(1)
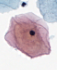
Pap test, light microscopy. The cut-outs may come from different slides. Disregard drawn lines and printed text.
Interpretation: superficial squamous cell(s).
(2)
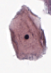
Seen here: superficial squamous cell(s) (category: normal cellular component).
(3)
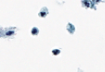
Neutrophil(s).
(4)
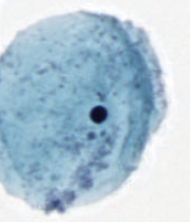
Interpretation: superficial squamous cell(s).
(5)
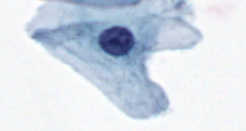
Intermediate squamous cell(s). Category: normal cellular component.